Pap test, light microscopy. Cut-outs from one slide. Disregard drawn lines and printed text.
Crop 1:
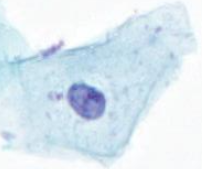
Interpretation: superficial squamous cell(s).
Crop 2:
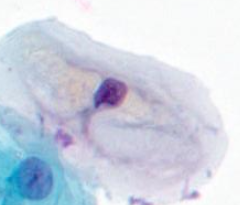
The finding here is superficial squamous cell(s).
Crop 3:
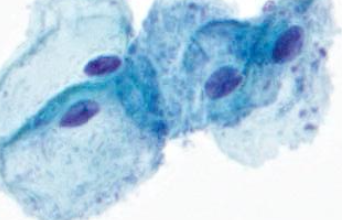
The finding here is Gardnerella vaginalis.
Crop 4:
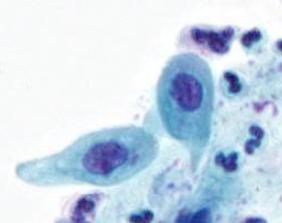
Seen here: ASC-H (category: epithelial cell abnormality, squamous).
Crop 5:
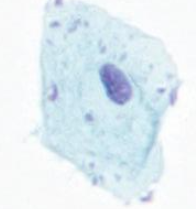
The finding here is Gardnerella vaginalis.
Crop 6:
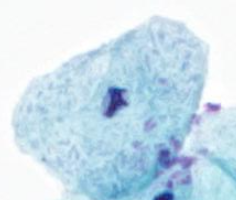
Superficial squamous cell(s). Category: normal cellular component.